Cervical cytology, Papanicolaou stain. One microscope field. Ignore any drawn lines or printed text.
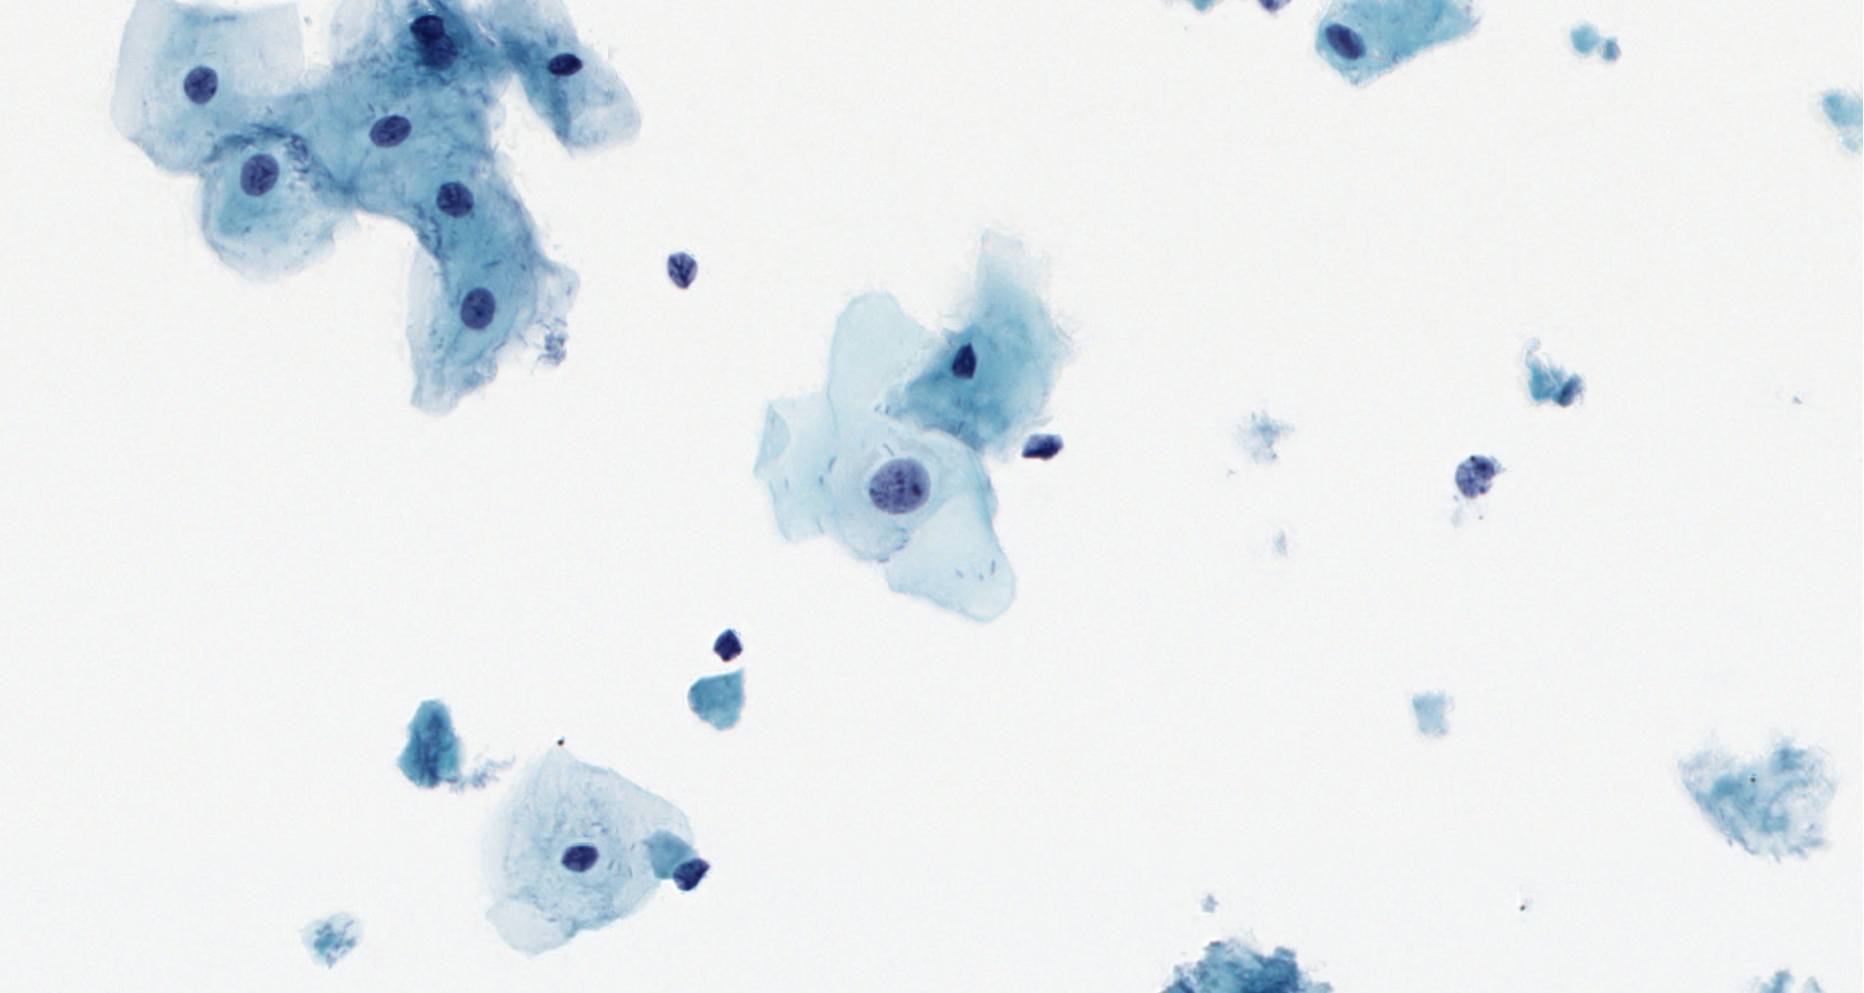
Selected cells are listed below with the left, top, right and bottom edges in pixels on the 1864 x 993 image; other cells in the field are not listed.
- left=746, top=250, right=1044, bottom=664: intermediate squamous cell(s)